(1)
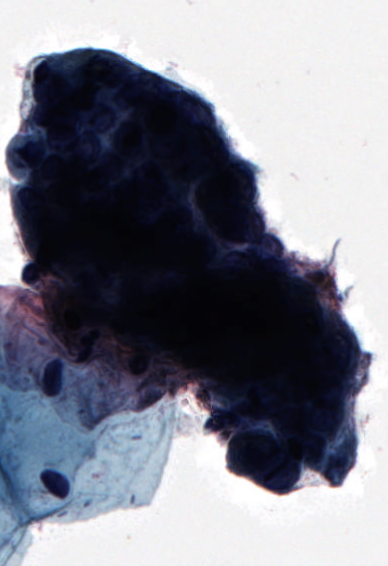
Cervical cytology, Papanicolaou stain.
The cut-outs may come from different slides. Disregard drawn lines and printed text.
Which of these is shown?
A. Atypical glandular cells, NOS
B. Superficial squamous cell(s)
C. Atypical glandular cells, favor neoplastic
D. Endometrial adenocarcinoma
A. Atypical glandular cells, NOS
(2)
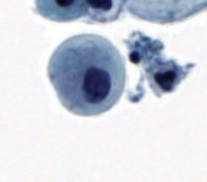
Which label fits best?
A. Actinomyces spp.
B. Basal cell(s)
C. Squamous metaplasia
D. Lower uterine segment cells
C. Squamous metaplasia
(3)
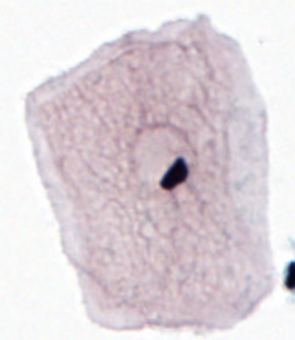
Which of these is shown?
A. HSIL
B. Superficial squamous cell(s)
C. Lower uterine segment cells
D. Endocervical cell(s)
B. Superficial squamous cell(s)